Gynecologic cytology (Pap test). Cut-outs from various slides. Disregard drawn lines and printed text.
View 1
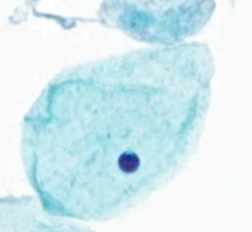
Interpretation: superficial squamous cell(s).
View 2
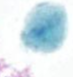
Trichomonas vaginalis. Category: organism.
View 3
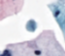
Seen here: Trichomonas vaginalis (category: organism).
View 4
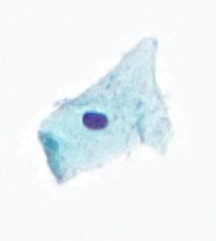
Superficial squamous cell(s).
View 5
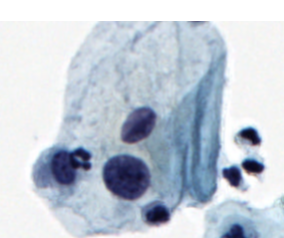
The finding here is intermediate squamous cell(s).